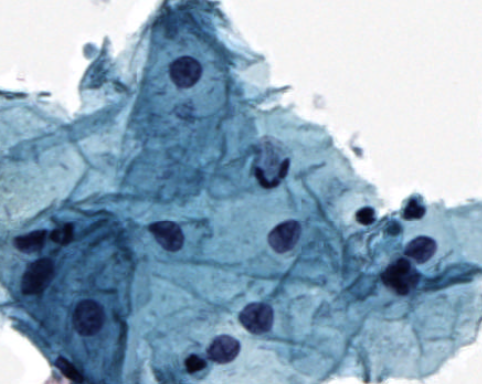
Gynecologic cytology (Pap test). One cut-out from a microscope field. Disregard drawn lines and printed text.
Interpretation: intermediate squamous cell(s).